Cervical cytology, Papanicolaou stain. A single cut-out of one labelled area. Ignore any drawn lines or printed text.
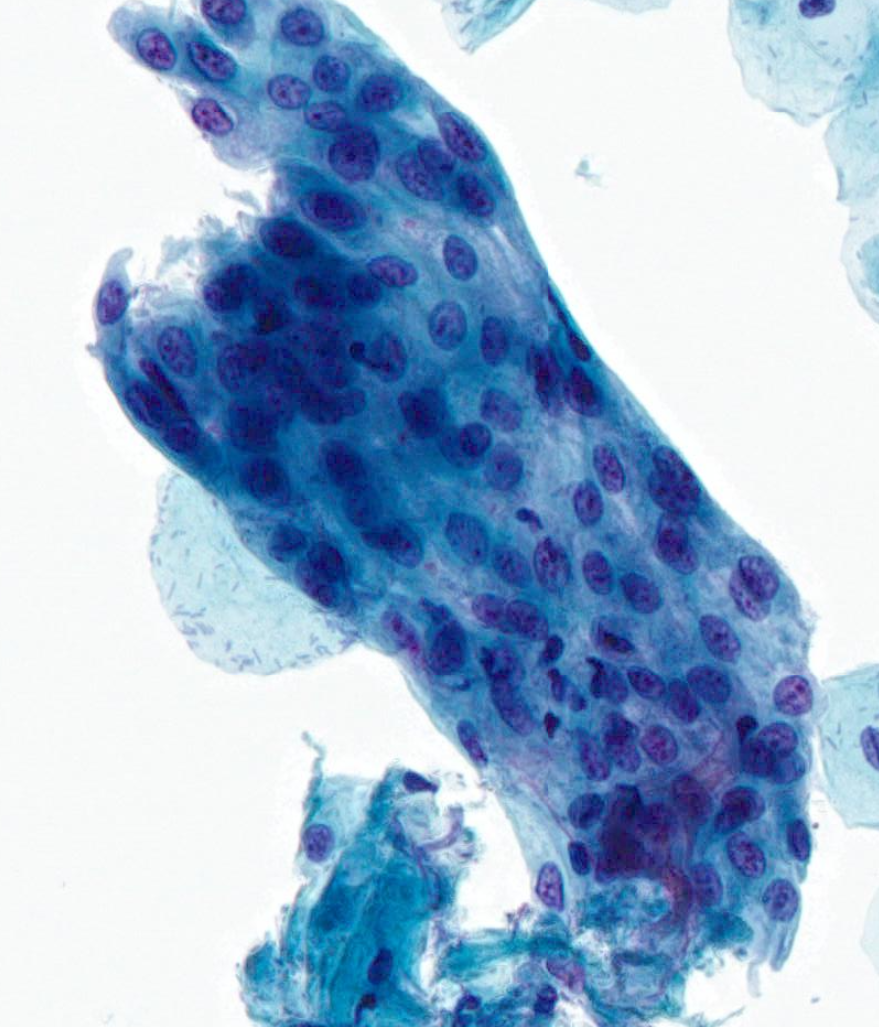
Seen here: squamous metaplasia (category: non-neoplastic finding).